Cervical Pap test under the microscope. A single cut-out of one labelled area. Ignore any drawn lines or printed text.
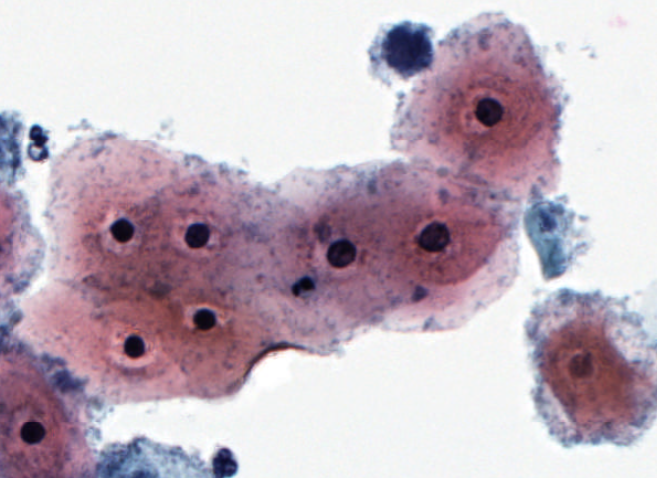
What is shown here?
Interpretation: Gardnerella vaginalis (shift in flora suggestive of bacterial vaginosis).